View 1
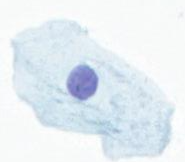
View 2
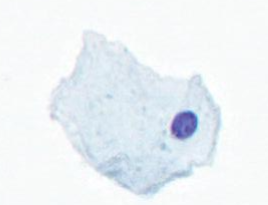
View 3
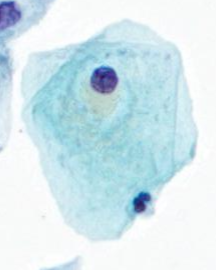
Pap test, light microscopy.
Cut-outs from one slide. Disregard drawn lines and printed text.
View 1: intermediate squamous cell(s)
View 2: intermediate squamous cell(s)
View 3: intermediate squamous cell(s)